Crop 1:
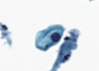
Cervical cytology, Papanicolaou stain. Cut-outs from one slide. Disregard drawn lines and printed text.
Interpretation: atypical squamous cells of undetermined significance (ASC-US).
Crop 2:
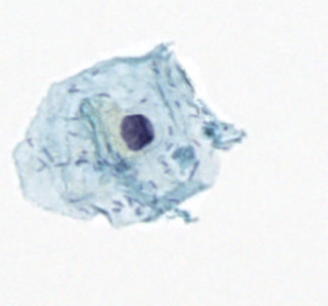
This shows intermediate squamous cell(s).
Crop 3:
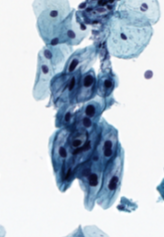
Interpretation: low-grade squamous intraepithelial lesion (LSIL).
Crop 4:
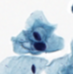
Read as atypical squamous cells of undetermined significance (ASC-US).